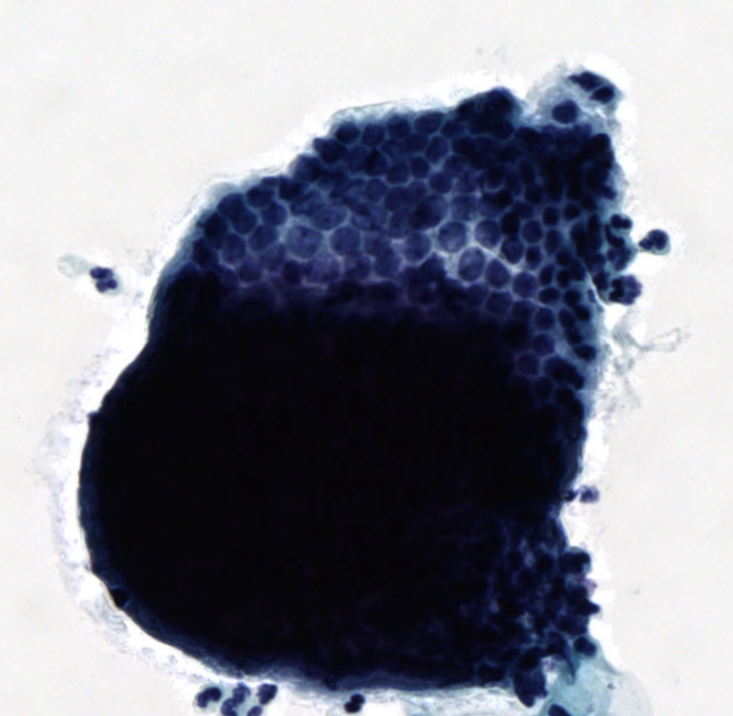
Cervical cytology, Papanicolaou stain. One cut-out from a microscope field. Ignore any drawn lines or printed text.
Interpretation: endometrial cells.